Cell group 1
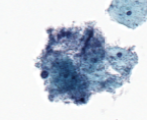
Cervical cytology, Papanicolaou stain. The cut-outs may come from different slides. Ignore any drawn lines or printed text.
This shows Gardnerella vaginalis (shift in flora suggestive of bacterial vaginosis).
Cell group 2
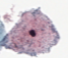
Superficial squamous cell(s).
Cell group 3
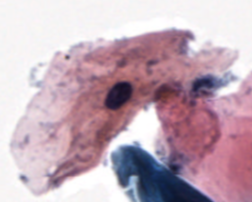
Interpretation: superficial squamous cell(s).
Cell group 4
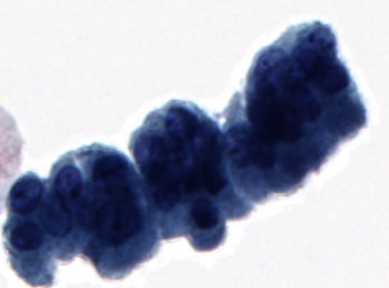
Read as endocervical glandular cell(s).
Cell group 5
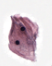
Interpretation: superficial squamous cell(s).
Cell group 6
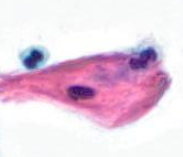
This shows superficial squamous cell(s).
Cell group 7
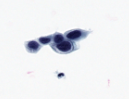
Seen here: HSIL (category: epithelial cell abnormality, squamous).
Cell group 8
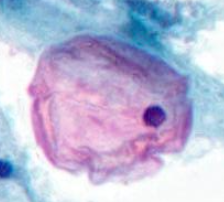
The finding here is superficial squamous cell(s).